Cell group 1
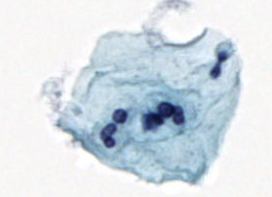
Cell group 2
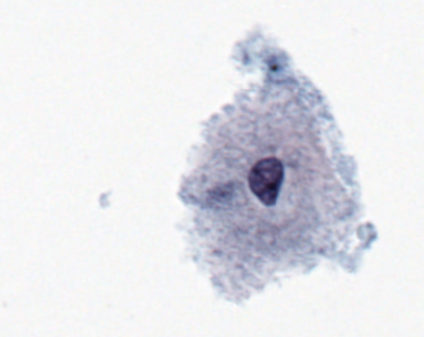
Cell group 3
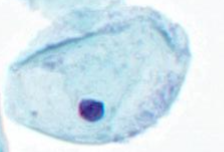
Cervical cytology, Papanicolaou stain.
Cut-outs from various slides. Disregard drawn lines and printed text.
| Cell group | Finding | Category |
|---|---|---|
| 1 | superficial squamous cell(s) | normal cellular component |
| 2 | Gardnerella vaginalis | organism |
| 3 | intermediate squamous cell(s) | normal cellular component |